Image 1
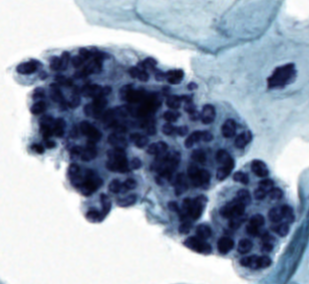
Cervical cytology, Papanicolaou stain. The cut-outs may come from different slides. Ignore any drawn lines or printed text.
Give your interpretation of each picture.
Interpretation: polymorphonuclear neutrophil(s).
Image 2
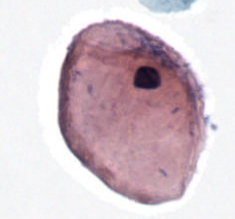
The finding here is superficial squamous cell(s).
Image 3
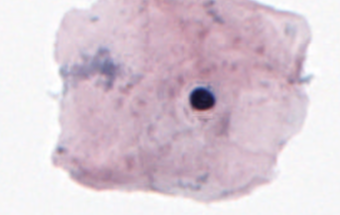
Superficial squamous cell(s). Category: normal cellular component.
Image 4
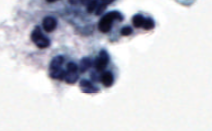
Polymorphonuclear neutrophil(s).
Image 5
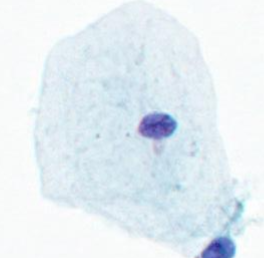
Intermediate squamous cell(s).
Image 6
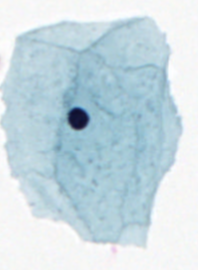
Seen here: superficial squamous cell(s) (category: normal cellular component).